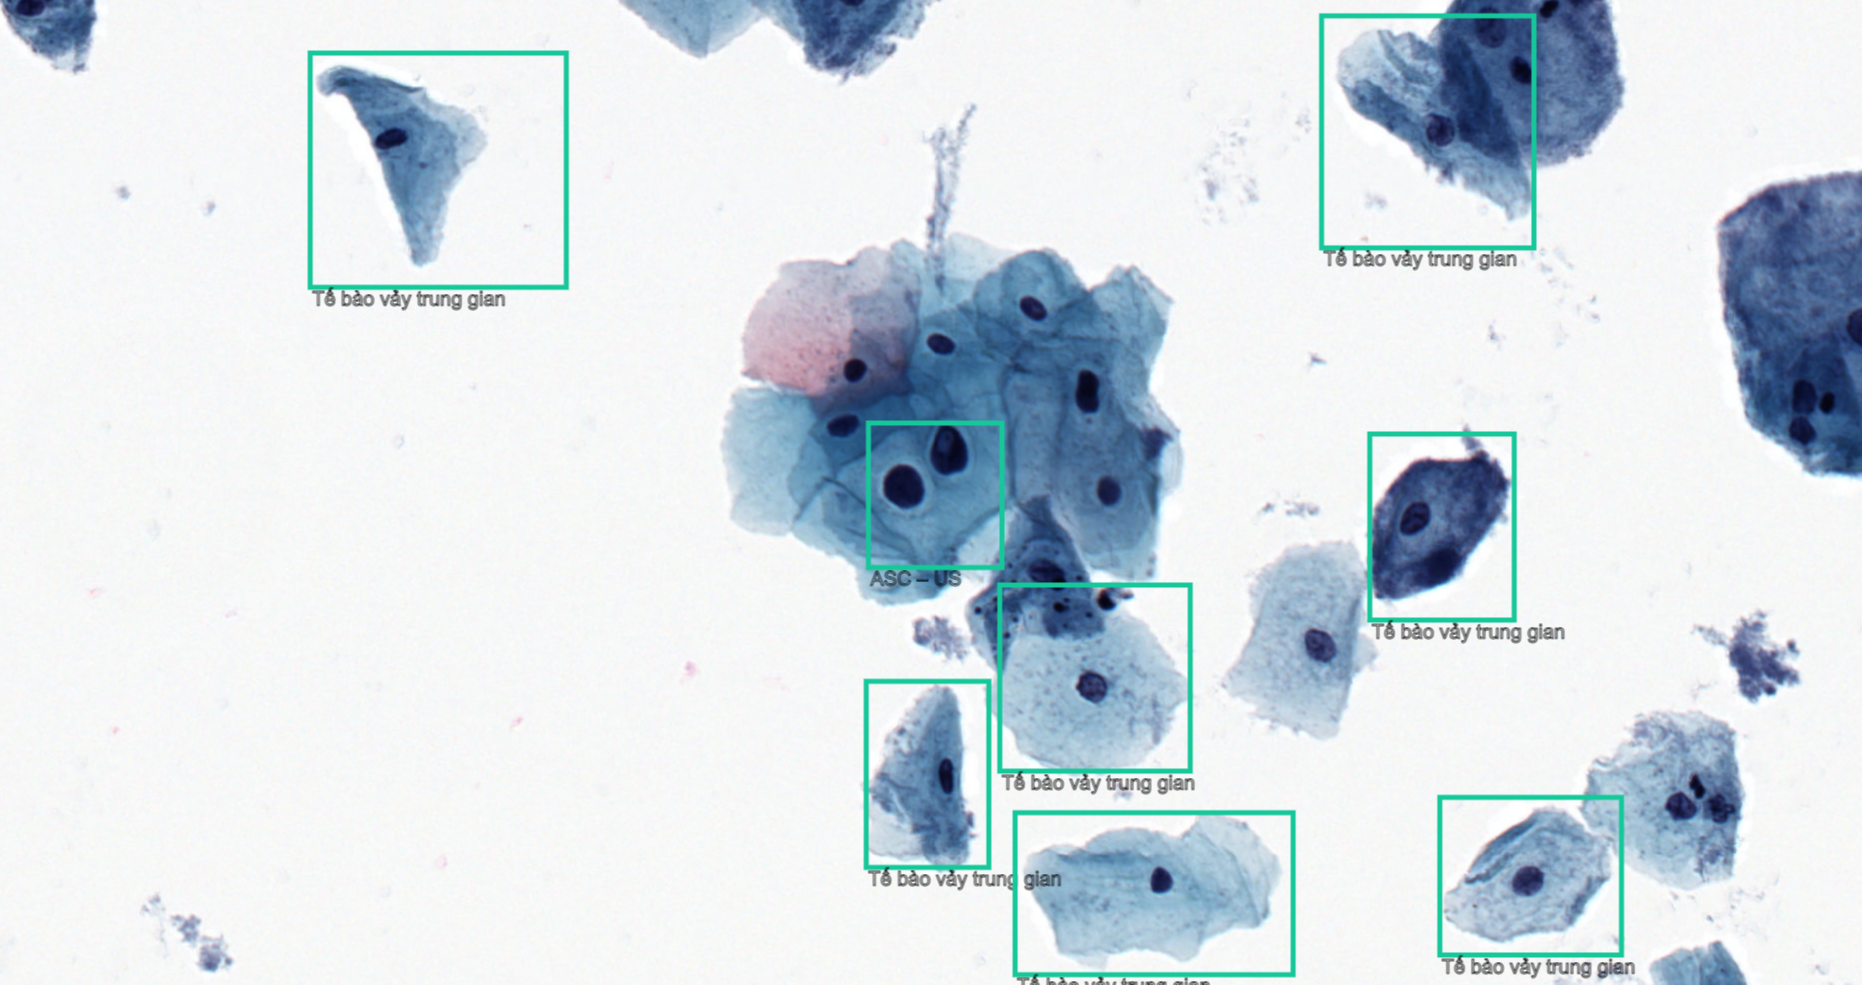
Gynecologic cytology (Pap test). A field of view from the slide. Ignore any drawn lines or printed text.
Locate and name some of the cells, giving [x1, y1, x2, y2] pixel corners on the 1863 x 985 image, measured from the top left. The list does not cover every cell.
Superficial squamous cell(s) at [311, 54, 567, 288]
Superficial squamous cell(s) at [716, 231, 928, 402]
Superficial squamous cell(s) at [867, 682, 989, 868]
Intermediate squamous cell(s) at [1000, 586, 1191, 772]
Superficial squamous cell(s) at [1016, 813, 1294, 975]
Intermediate squamous cell(s) at [1322, 16, 1534, 248]
Gardnerella vaginalis at [1370, 434, 1515, 621]
Intermediate squamous cell(s) at [1440, 798, 1622, 956]